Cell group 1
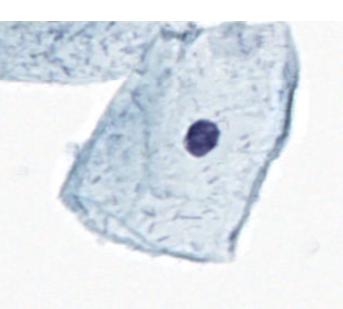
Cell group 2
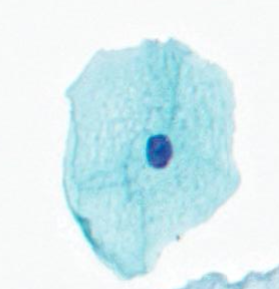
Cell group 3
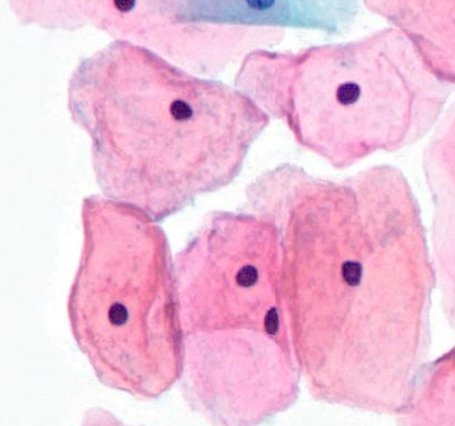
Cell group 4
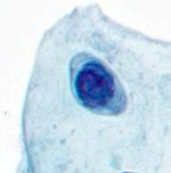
Pap test, light microscopy.
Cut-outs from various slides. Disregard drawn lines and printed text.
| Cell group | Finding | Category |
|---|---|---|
| 1 | intermediate squamous cell(s) | normal cellular component |
| 2 | intermediate squamous cell(s) | normal cellular component |
| 3 | superficial squamous cell(s) | normal cellular component |
| 4 | low-grade squamous intraepithelial lesion (LSIL) | epithelial cell abnormality, squamous |